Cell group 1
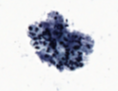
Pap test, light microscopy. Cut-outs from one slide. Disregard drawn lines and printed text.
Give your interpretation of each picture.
Interpretation: polymorphonuclear neutrophil(s).
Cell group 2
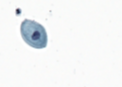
Parabasal cell(s). Category: normal cellular component.
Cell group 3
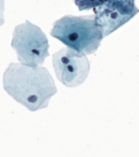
Superficial squamous cell(s).